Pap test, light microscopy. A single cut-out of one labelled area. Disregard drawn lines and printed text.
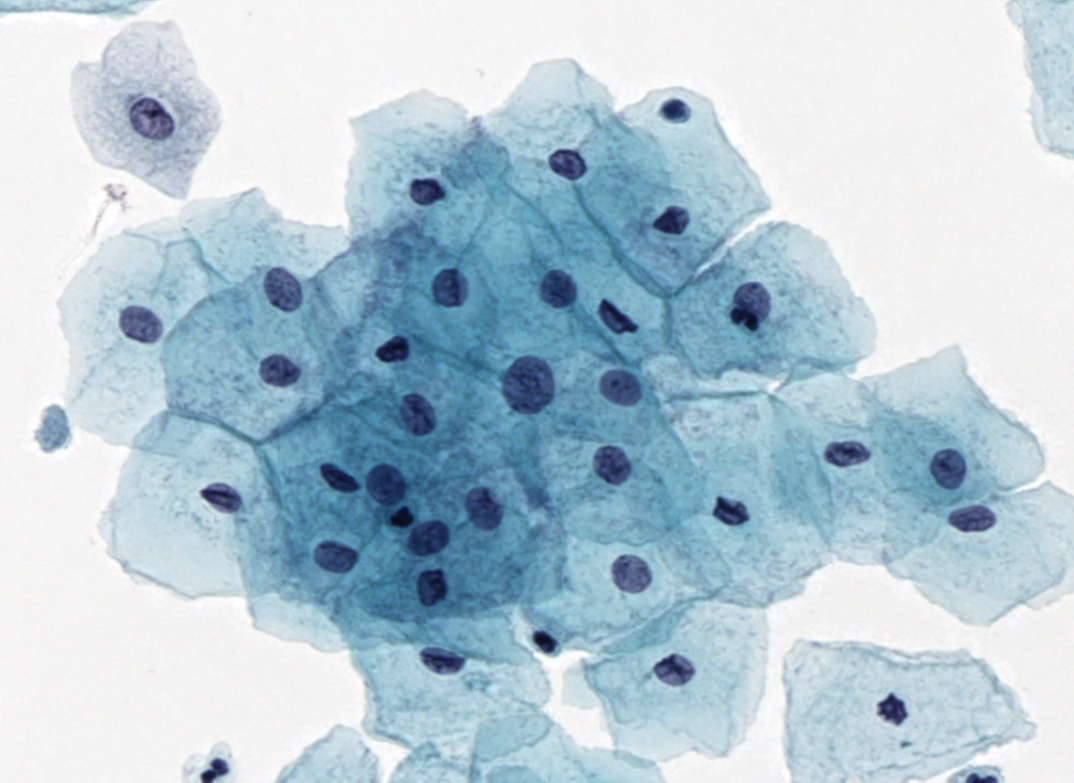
Intermediate squamous cell(s). Category: normal cellular component.